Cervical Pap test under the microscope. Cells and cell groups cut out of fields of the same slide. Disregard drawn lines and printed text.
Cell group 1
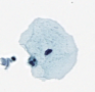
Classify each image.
Interpretation: intermediate squamous cell(s).
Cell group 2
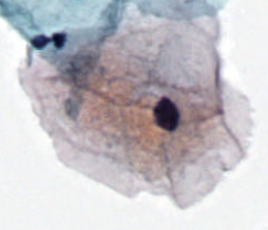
The finding here is superficial squamous cell(s).
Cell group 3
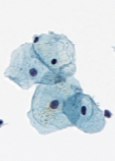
The finding here is intermediate squamous cell(s).
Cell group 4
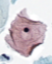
The finding here is superficial squamous cell(s).
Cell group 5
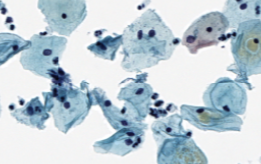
Read as intermediate squamous cell(s).
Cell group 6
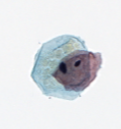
Seen here: superficial squamous cell(s) (category: normal cellular component).
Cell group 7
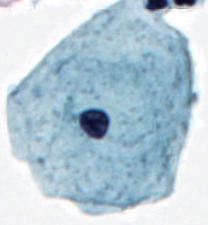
This shows intermediate squamous cell(s).
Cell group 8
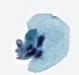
Intermediate squamous cell(s). Category: normal cellular component.